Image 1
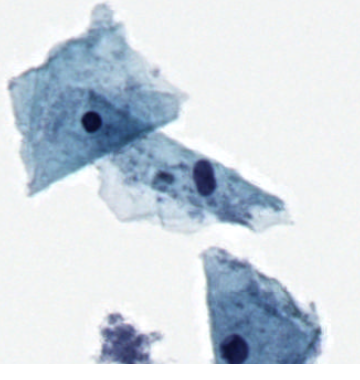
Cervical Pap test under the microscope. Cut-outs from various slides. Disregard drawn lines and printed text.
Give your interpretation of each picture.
Intermediate squamous cell(s).
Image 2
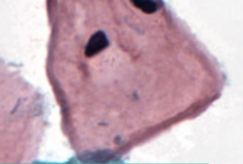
Read as superficial squamous cell(s).
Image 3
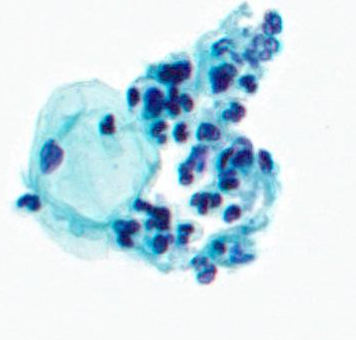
Read as polymorphonuclear neutrophil(s).